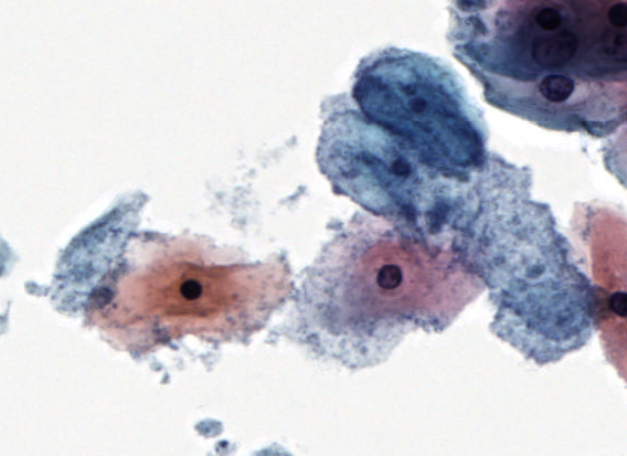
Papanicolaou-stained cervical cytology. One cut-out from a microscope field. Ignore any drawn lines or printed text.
The finding here is Gardnerella vaginalis.